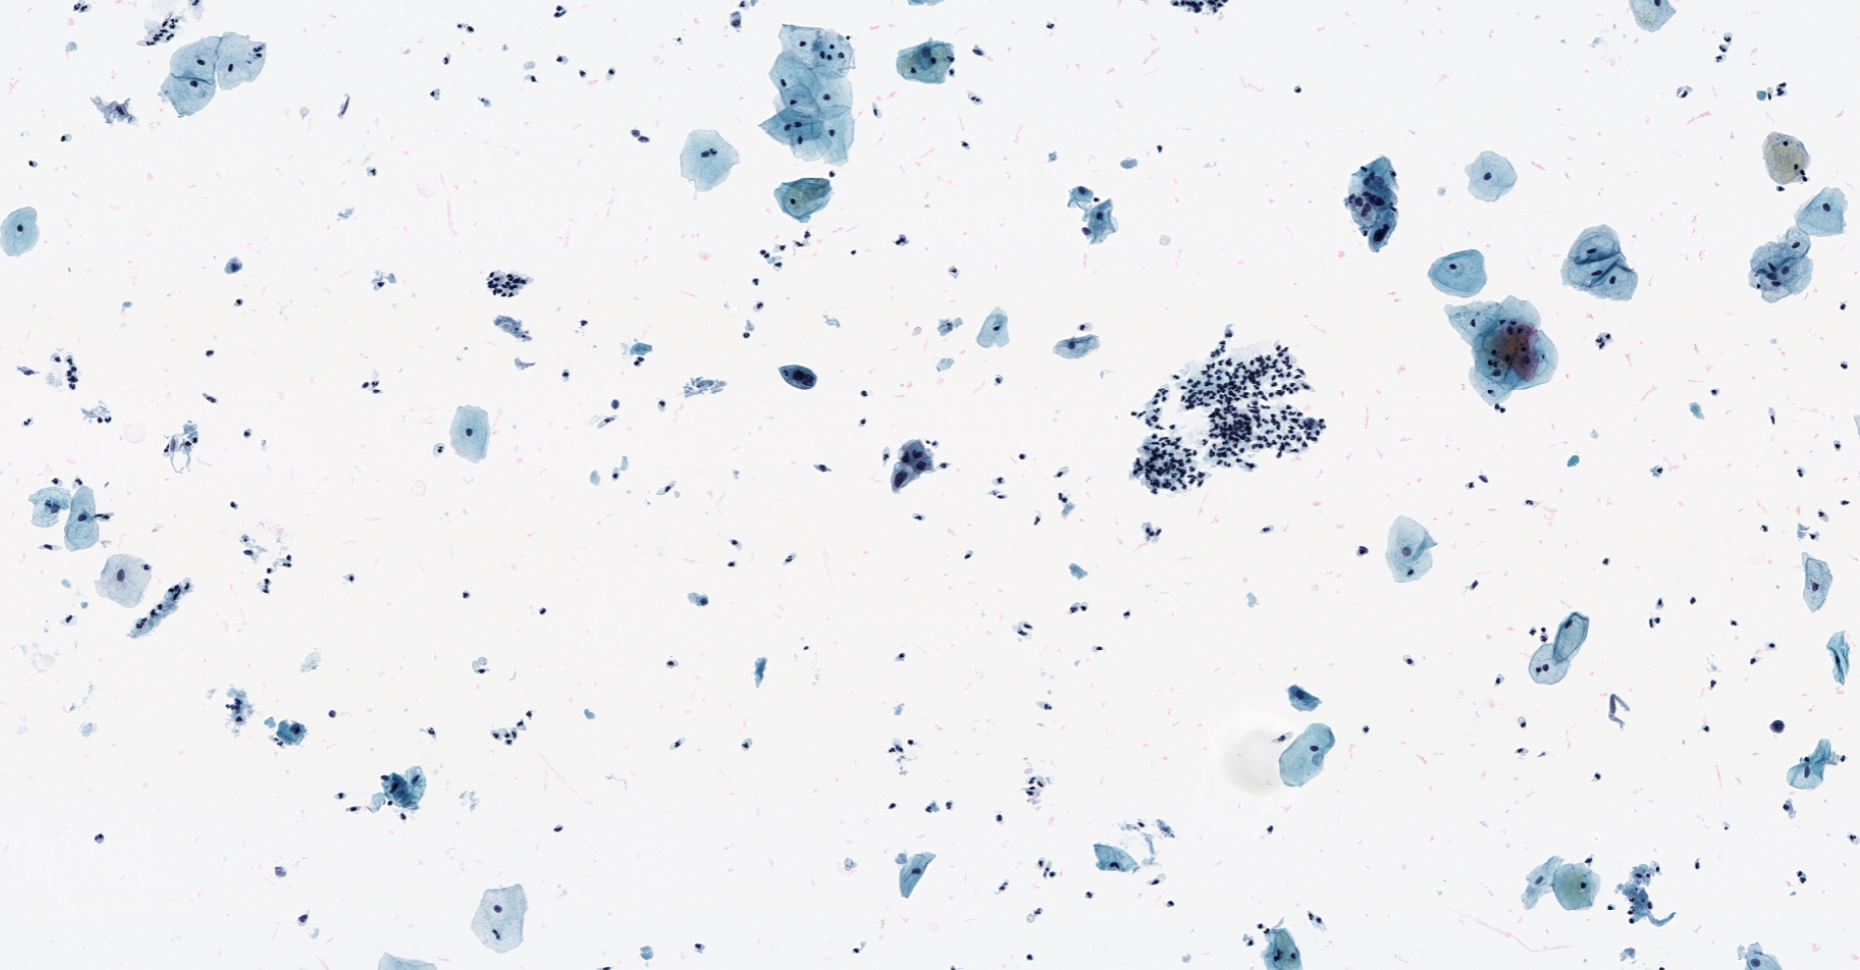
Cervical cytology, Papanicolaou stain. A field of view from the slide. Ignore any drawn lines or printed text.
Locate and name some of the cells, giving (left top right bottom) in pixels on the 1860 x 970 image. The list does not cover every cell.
High-grade squamous intraepithelial lesion (HSIL) at (765 359 833 401)
High-grade squamous intraepithelial lesion (HSIL) at (848 416 1018 543)